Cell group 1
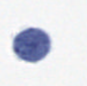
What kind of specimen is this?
Papanicolaou-stained cervical cytology.
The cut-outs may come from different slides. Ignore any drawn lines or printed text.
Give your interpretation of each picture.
Lymphocyte(s).
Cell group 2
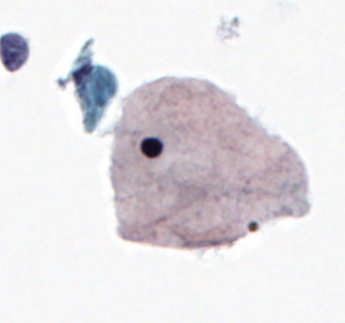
Superficial squamous cell(s).
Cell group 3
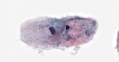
Superficial squamous cell(s).
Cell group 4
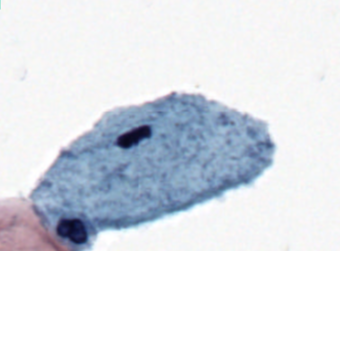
Read as superficial squamous cell(s).
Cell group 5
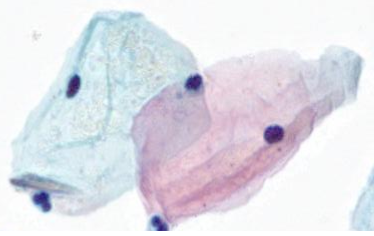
The finding here is superficial squamous cell(s).
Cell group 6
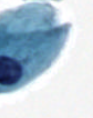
The finding here is squamous metaplasia.
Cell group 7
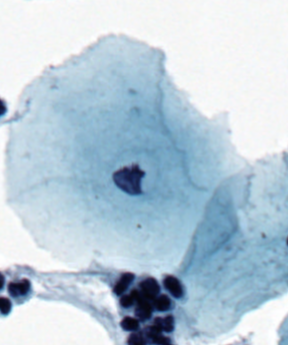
Intermediate squamous cell(s).
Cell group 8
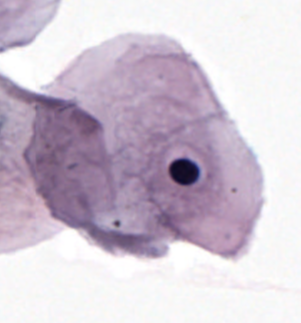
This shows superficial squamous cell(s).